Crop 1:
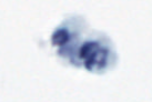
Pap test, light microscopy.
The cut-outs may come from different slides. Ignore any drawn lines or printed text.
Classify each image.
Interpretation: polymorphonuclear neutrophil(s).
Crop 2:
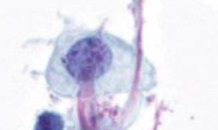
The finding here is LSIL.
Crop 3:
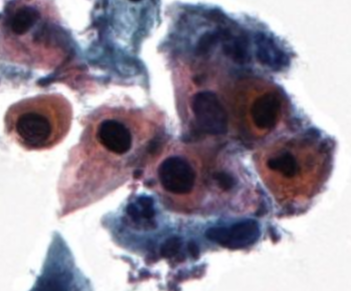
This shows squamous cell carcinoma.
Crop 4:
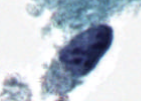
High-grade squamous intraepithelial lesion (HSIL). Category: epithelial cell abnormality, squamous.
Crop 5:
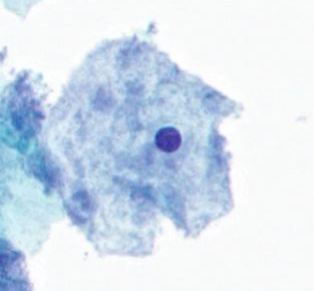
The finding here is shift in flora suggestive of bacterial vaginosis.
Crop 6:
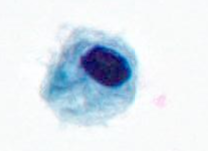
This shows high-grade squamous intraepithelial lesion (HSIL).
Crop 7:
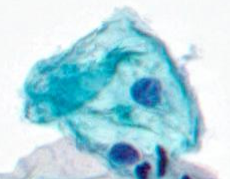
ASC-US. Category: epithelial cell abnormality, squamous.
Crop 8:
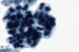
This shows polymorphonuclear neutrophil(s).